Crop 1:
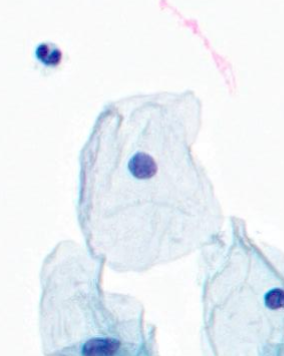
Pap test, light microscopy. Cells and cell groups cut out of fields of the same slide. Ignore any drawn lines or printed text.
Seen here: intermediate squamous cell(s) (category: normal cellular component).
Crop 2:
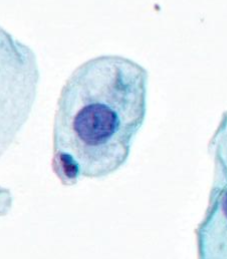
Seen here: atypical squamous cells of undetermined significance (ASC-US) (category: epithelial cell abnormality, squamous).
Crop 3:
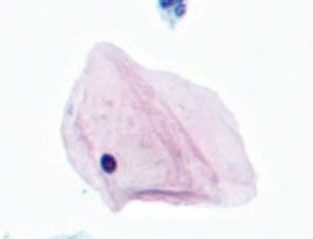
Superficial squamous cell(s).
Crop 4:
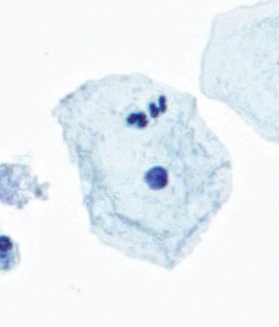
Read as superficial squamous cell(s).
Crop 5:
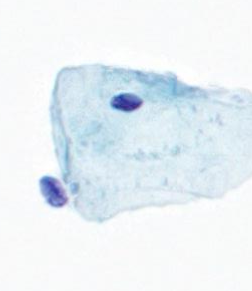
Superficial squamous cell(s). Category: normal cellular component.